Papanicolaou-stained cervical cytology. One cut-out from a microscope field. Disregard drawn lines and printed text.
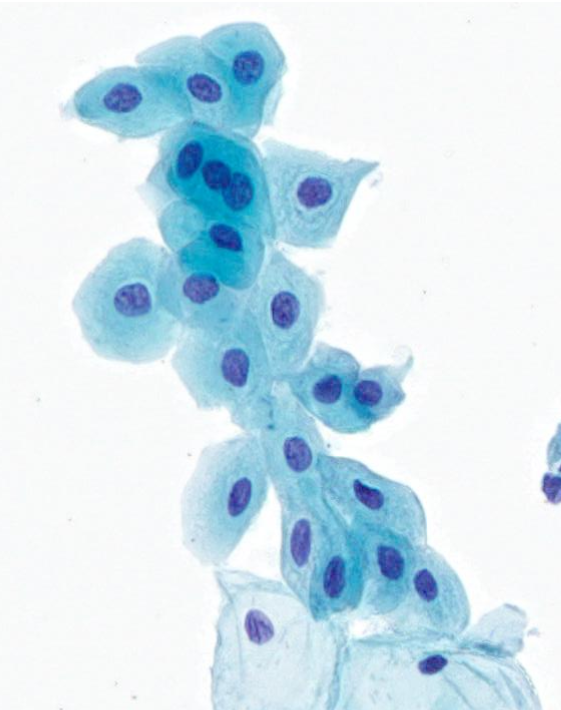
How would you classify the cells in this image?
This shows squamous metaplasia.